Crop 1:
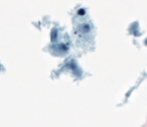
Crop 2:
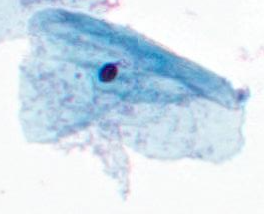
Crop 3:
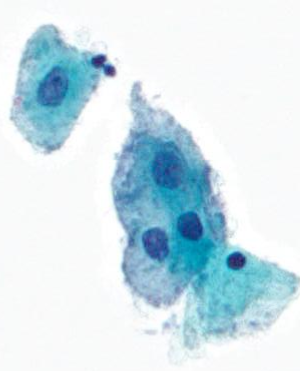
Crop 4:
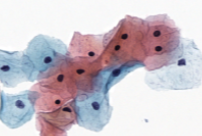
Gynecologic cytology (Pap test).
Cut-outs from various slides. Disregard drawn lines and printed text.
Crop 1: Trichomonas vaginalis
Crop 2: superficial squamous cell(s)
Crop 3: squamous metaplasia
Crop 4: superficial squamous cell(s)